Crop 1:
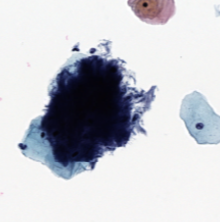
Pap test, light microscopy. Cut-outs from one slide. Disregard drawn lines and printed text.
This shows bacteria morphologically consistent with Actinomyces spp.
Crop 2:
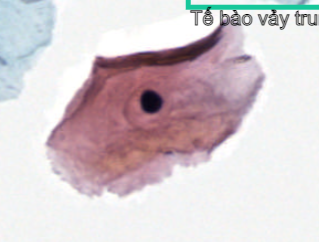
Superficial squamous cell(s).
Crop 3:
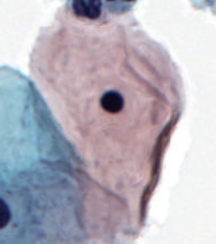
The finding here is superficial squamous cell(s).
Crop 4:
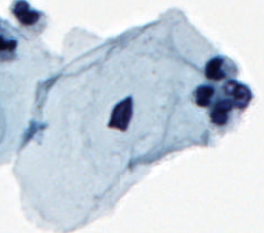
Superficial squamous cell(s). Category: normal cellular component.
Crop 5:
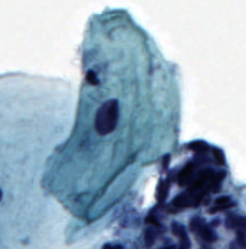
Seen here: intermediate squamous cell(s) (category: normal cellular component).
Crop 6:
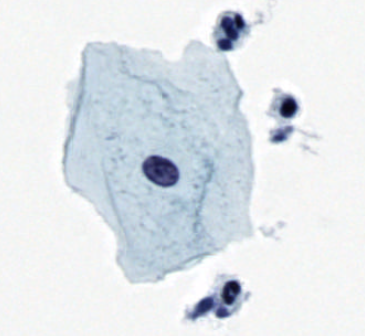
Intermediate squamous cell(s). Category: normal cellular component.
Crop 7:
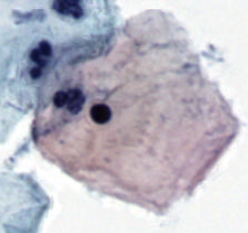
Seen here: superficial squamous cell(s) (category: normal cellular component).
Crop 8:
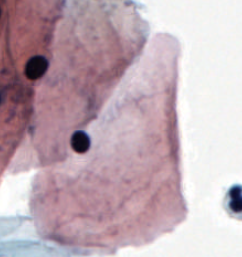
Read as superficial squamous cell(s).